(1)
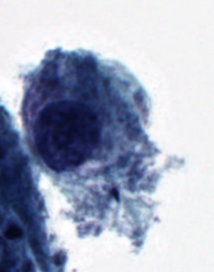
Pap test, light microscopy.
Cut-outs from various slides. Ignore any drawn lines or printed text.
Seen here: ASC-H (category: epithelial cell abnormality, squamous).
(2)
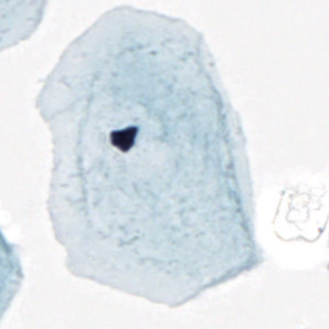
Superficial squamous cell(s). Category: normal cellular component.
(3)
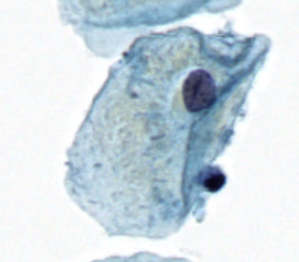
Intermediate squamous cell(s).
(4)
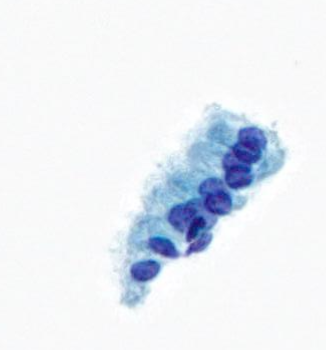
Seen here: endocervical glandular cell(s) (category: normal cellular component).